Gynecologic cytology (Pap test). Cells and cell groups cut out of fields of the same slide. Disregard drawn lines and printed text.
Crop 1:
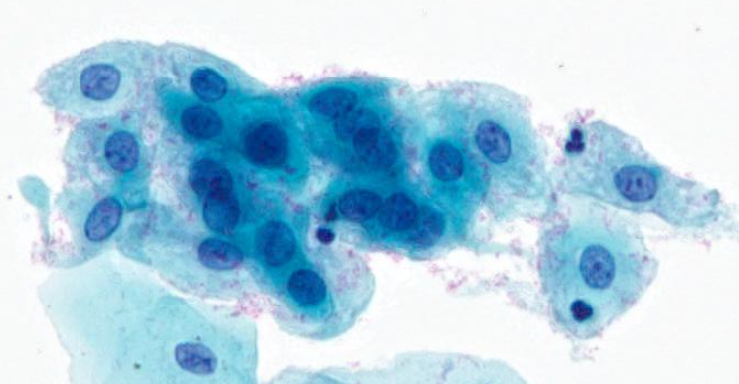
{"finding": "squamous metaplasia", "category": "non-neoplastic finding"}
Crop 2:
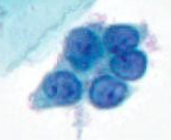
{"finding": "squamous metaplasia", "category": "non-neoplastic finding"}
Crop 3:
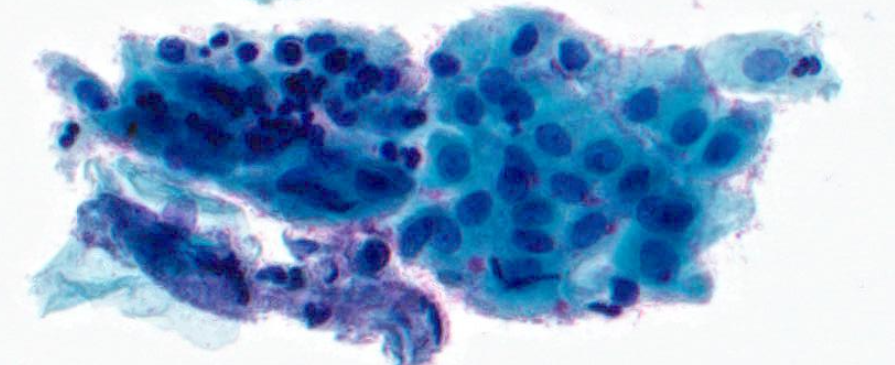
{"finding": "squamous metaplasia", "category": "non-neoplastic finding"}
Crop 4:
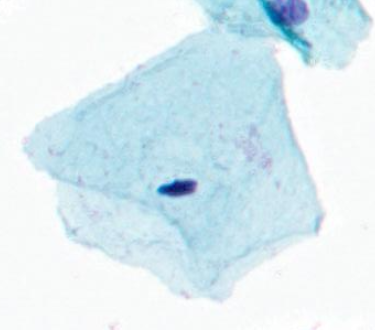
{"finding": "superficial squamous cell(s)", "category": "normal cellular component"}
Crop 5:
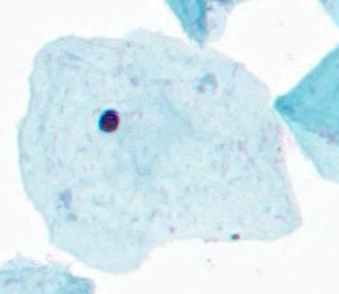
{"finding": "superficial squamous cell(s)", "category": "normal cellular component"}
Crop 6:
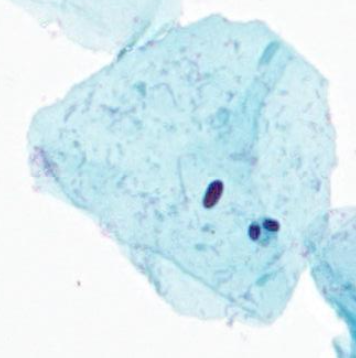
{"finding": "superficial squamous cell(s)", "category": "normal cellular component"}